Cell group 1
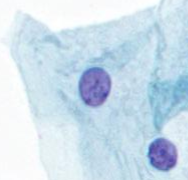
Gynecologic cytology (Pap test).
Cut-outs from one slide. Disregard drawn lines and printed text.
{"finding": "intermediate squamous cell(s)", "category": "normal cellular component"}
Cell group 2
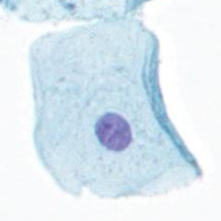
{"finding": "intermediate squamous cell(s)", "category": "normal cellular component"}